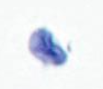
Cervical cytology, Papanicolaou stain.
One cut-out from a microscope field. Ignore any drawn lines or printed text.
The finding here is lymphocyte(s).